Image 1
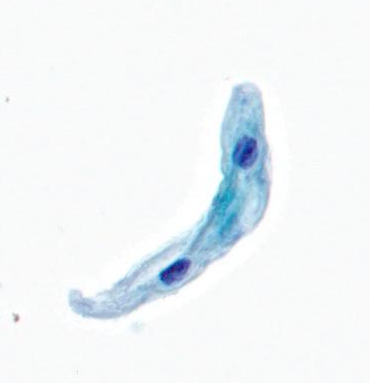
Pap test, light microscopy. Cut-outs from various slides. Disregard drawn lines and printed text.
Seen here: ASC-H (category: epithelial cell abnormality, squamous).
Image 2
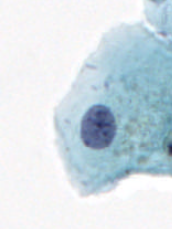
This shows intermediate squamous cell(s).
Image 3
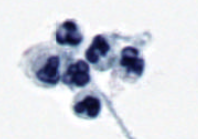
Neutrophil(s).
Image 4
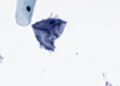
Gardnerella vaginalis. Category: organism.